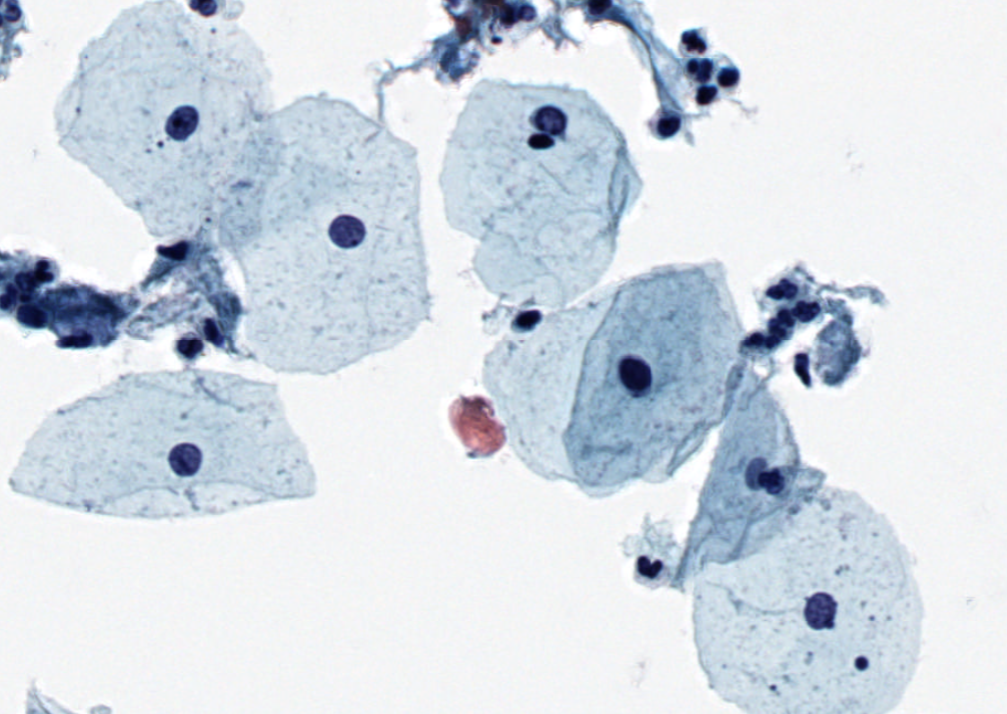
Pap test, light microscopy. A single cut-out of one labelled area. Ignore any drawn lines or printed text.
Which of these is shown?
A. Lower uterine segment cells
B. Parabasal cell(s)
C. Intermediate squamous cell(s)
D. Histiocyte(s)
C. Intermediate squamous cell(s)